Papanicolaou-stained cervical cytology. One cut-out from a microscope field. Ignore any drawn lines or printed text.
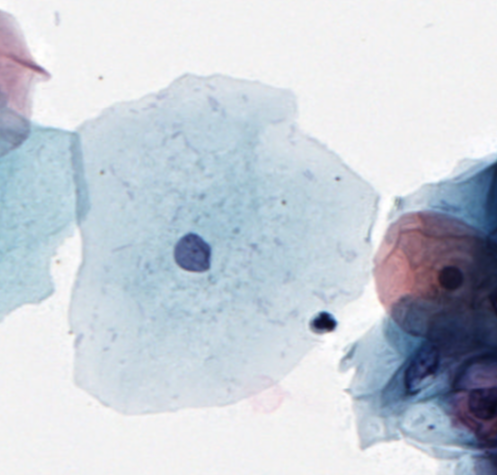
Finding: intermediate squamous cell(s)
Category: normal cellular component